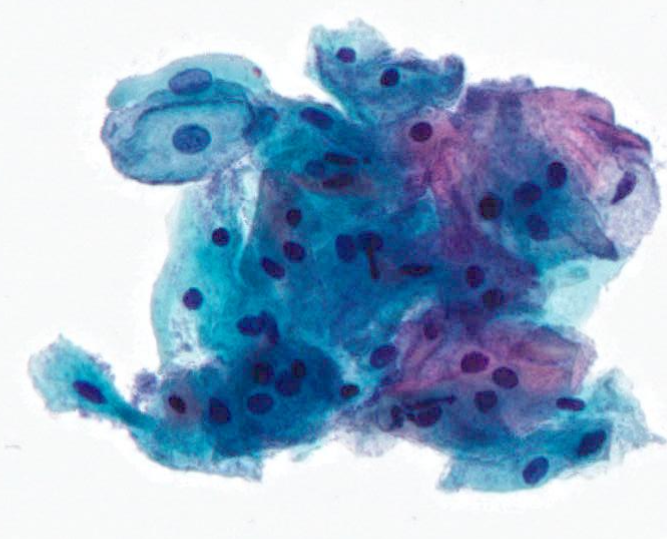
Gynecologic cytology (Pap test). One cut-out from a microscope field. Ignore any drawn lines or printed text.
Interpretation: Gardnerella vaginalis (shift in flora suggestive of bacterial vaginosis).